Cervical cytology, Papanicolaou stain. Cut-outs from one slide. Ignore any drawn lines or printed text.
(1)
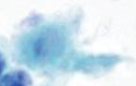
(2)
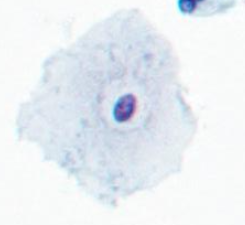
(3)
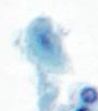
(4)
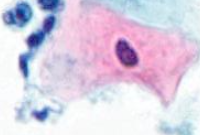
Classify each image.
Image 1: Trichomonas vaginalis
Image 2: superficial squamous cell(s)
Image 3: Trichomonas vaginalis
Image 4: superficial squamous cell(s)